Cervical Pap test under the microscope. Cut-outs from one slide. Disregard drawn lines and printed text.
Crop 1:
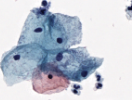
Intermediate squamous cell(s).
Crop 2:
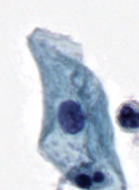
Intermediate squamous cell(s). Category: normal cellular component.